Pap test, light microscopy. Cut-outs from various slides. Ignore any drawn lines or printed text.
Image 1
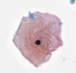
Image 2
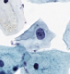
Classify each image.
Image 1: superficial squamous cell(s)
Image 2: intermediate squamous cell(s)